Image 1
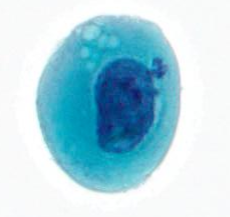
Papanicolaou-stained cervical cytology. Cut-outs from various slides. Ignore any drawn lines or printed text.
Read as atypical squamous cells of undetermined significance (ASC-US).
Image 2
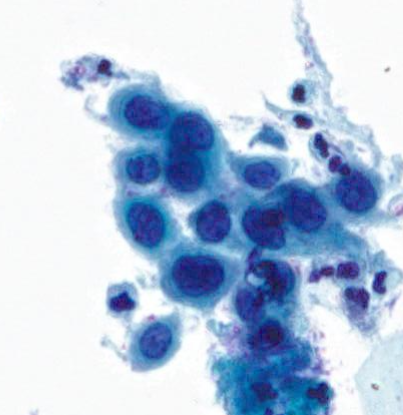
HSIL. Category: epithelial cell abnormality, squamous.
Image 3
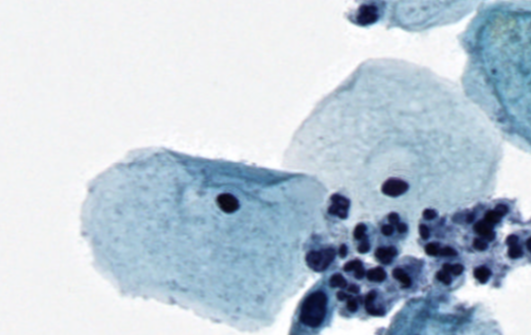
Read as superficial squamous cell(s).
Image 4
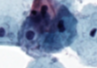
Seen here: shift in flora suggestive of bacterial vaginosis (category: organism).